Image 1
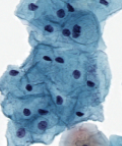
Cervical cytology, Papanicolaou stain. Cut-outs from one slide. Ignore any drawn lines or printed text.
{"finding": "intermediate squamous cell(s)", "category": "normal cellular component"}
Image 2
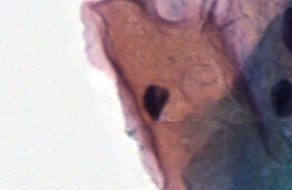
{"finding": "squamous metaplasia", "category": "non-neoplastic finding"}
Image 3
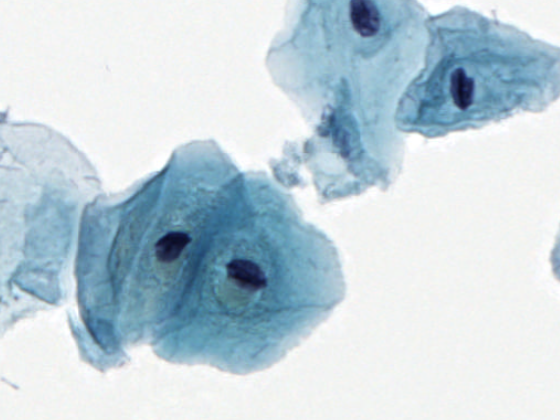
{"finding": "intermediate squamous cell(s)", "category": "normal cellular component"}
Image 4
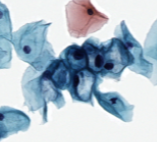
{"finding": "LSIL", "category": "epithelial cell abnormality, squamous"}
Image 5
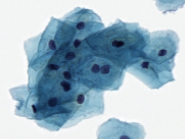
{"finding": "intermediate squamous cell(s)", "category": "normal cellular component"}
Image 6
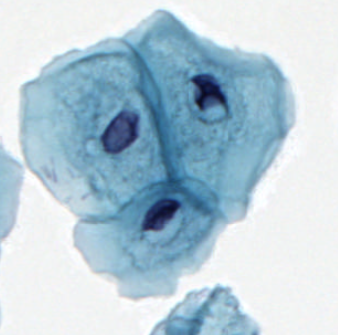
{"finding": "intermediate squamous cell(s)", "category": "normal cellular component"}